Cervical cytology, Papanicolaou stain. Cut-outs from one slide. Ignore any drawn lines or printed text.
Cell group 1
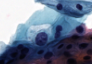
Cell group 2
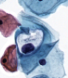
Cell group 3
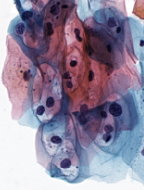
Cell group 1: LSIL
Cell group 2: LSIL
Cell group 3: LSIL